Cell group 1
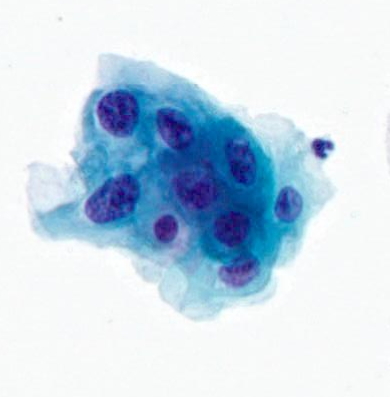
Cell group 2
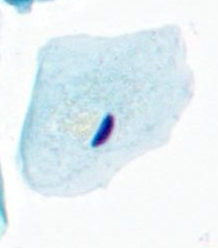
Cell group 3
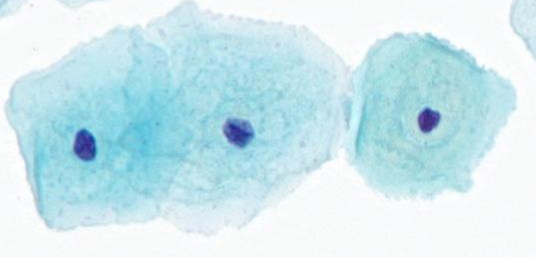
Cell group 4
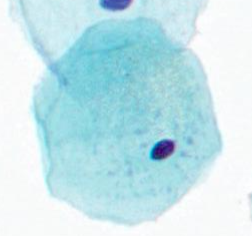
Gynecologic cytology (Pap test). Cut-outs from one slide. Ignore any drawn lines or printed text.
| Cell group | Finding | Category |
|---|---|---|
| 1 | atypical squamous cells of undetermined significance (ASC-US) | epithelial cell abnormality, squamous |
| 2 | superficial squamous cell(s) | normal cellular component |
| 3 | intermediate squamous cell(s) | normal cellular component |
| 4 | superficial squamous cell(s) | normal cellular component |